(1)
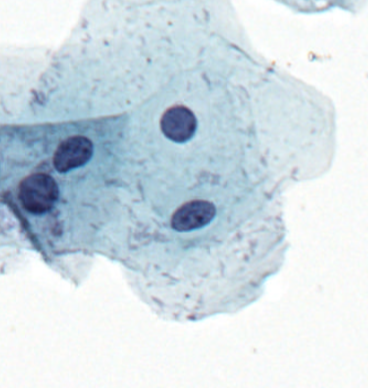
Cervical cytology, Papanicolaou stain.
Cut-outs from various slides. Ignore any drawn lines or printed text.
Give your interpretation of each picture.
This shows intermediate squamous cell(s).
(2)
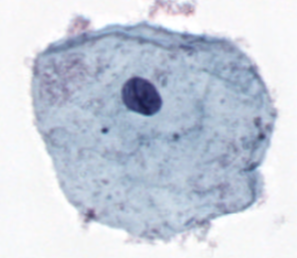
Read as intermediate squamous cell(s).
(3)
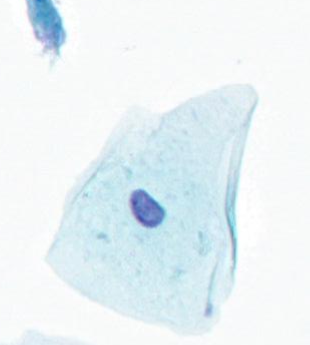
ASC-US. Category: epithelial cell abnormality, squamous.
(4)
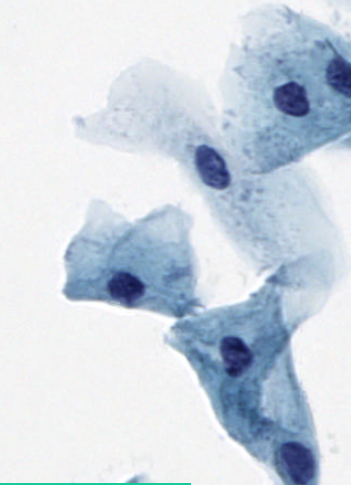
This shows intermediate squamous cell(s).